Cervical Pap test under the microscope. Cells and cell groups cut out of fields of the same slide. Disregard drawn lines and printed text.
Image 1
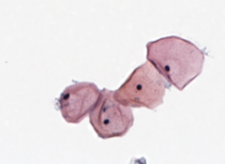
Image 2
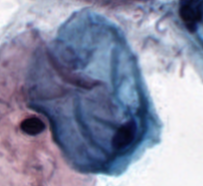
{"image_1": "superficial squamous cell(s)", "image_2": "intermediate squamous cell(s)"}